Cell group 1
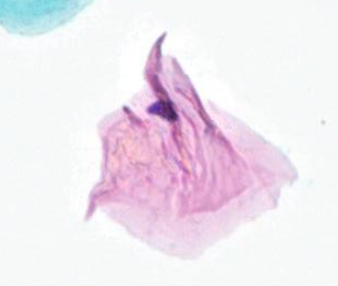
Cervical cytology, Papanicolaou stain.
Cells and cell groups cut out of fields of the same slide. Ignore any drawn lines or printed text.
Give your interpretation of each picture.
Superficial squamous cell(s). Category: normal cellular component.
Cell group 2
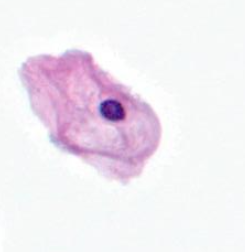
The finding here is superficial squamous cell(s).
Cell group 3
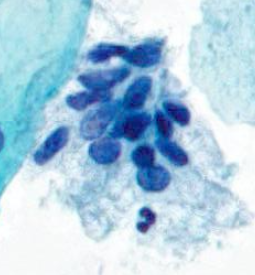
Interpretation: endocervical cell(s).
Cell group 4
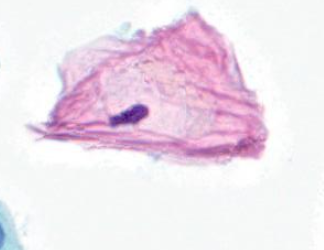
Seen here: superficial squamous cell(s) (category: normal cellular component).
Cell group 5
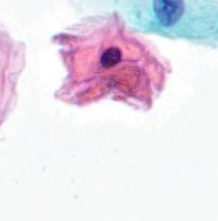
Seen here: superficial squamous cell(s) (category: normal cellular component).